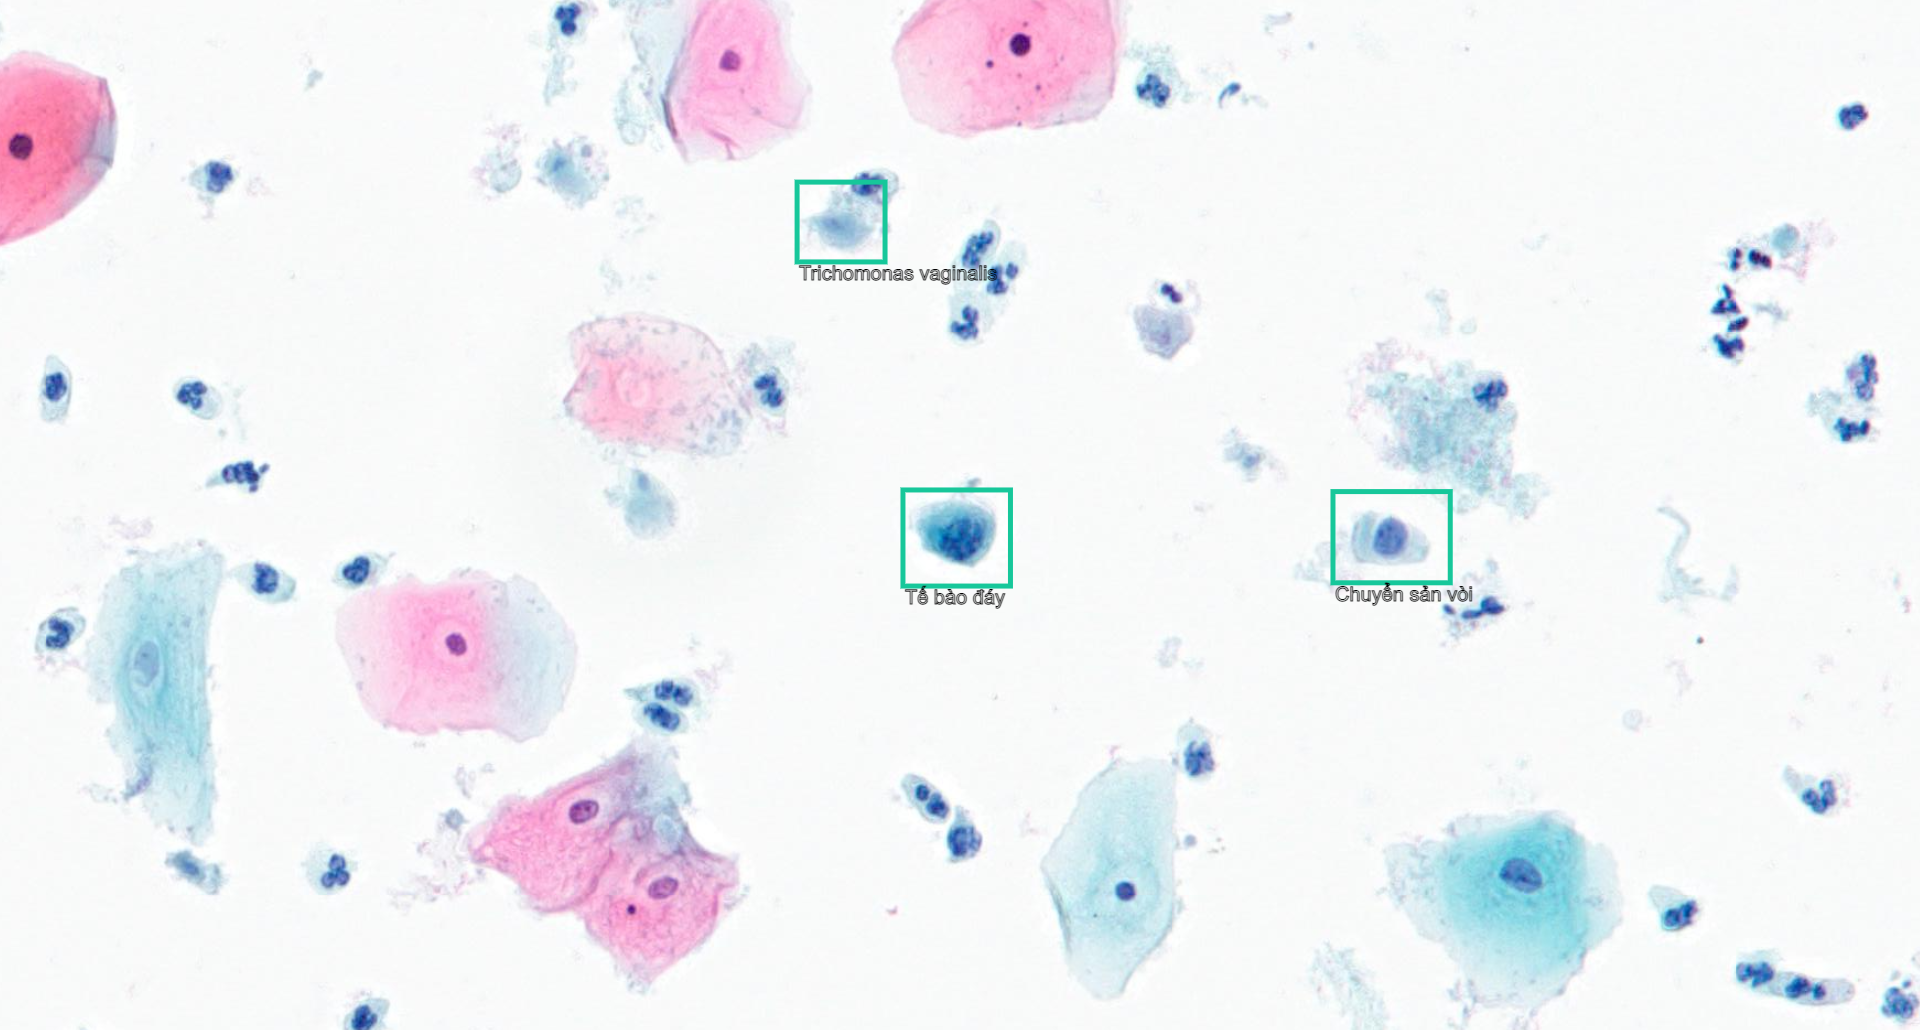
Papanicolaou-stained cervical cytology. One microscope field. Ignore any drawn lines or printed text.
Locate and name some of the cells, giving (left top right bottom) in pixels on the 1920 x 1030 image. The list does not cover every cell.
- (328 552 585 760): superficial squamous cell(s)
- (602 454 683 544): Trichomonas vaginalis
- (797 182 885 262): Trichomonas vaginalis
- (1020 742 1217 1010): superficial squamous cell(s)